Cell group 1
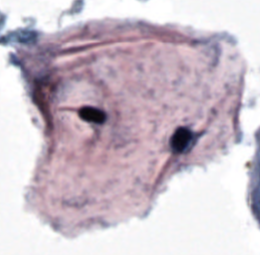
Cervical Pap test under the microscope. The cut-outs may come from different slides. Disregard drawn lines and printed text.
Read as superficial squamous cell(s).
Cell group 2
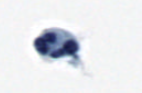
This shows polymorphonuclear neutrophil(s).
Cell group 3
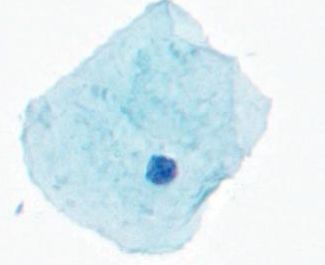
Intermediate squamous cell(s).
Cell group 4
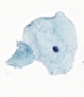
Superficial squamous cell(s).
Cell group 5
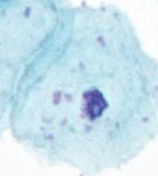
Seen here: superficial squamous cell(s) (category: normal cellular component).
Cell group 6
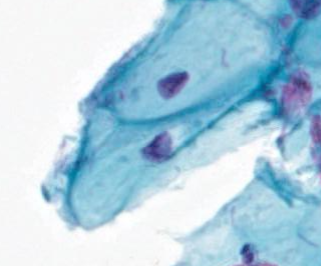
The finding here is intermediate squamous cell(s).
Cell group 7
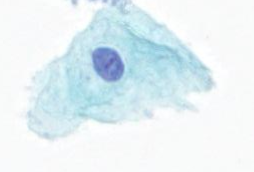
Intermediate squamous cell(s). Category: normal cellular component.
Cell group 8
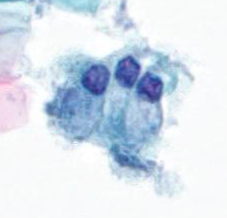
Interpretation: endocervical cell(s).